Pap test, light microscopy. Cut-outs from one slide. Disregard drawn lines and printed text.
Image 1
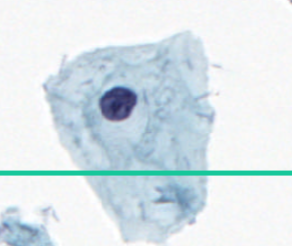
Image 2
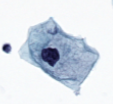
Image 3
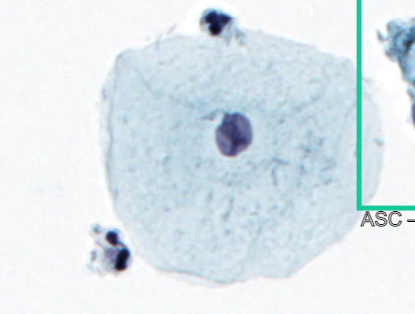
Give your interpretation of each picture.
Image 1: intermediate squamous cell(s)
Image 2: low-grade squamous intraepithelial lesion (LSIL)
Image 3: intermediate squamous cell(s)